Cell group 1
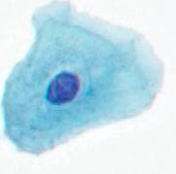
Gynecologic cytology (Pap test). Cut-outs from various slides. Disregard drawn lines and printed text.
{"finding": "ASC-US", "category": "epithelial cell abnormality, squamous"}
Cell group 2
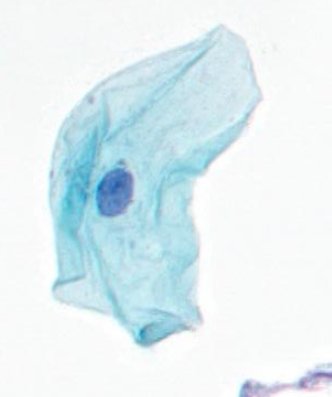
{"finding": "intermediate squamous cell(s)", "category": "normal cellular component"}
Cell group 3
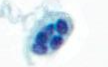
{"finding": "neutrophil(s)"}
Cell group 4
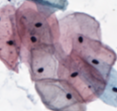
{"finding": "superficial squamous cell(s)", "category": "normal cellular component"}